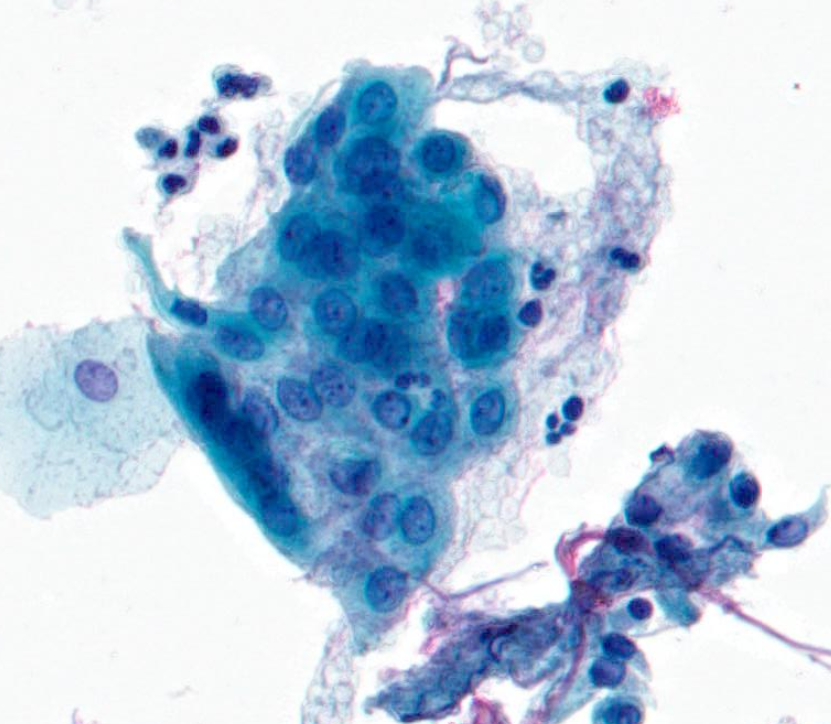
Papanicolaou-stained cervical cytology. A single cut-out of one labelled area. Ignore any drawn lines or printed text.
Fungal organisms morphologically consistent with Candida spp.